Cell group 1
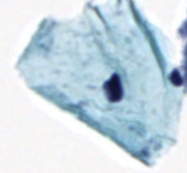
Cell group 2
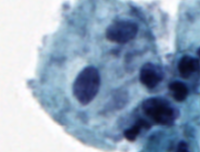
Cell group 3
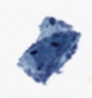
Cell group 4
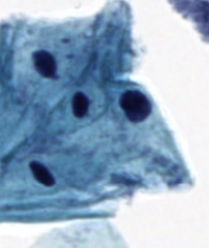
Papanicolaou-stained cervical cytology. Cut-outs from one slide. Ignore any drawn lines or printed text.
{"cell_group_1": "superficial squamous cell(s)", "cell_group_2": "Gardnerella vaginalis", "cell_group_3": "Gardnerella vaginalis", "cell_group_4": "superficial squamous cell(s)"}